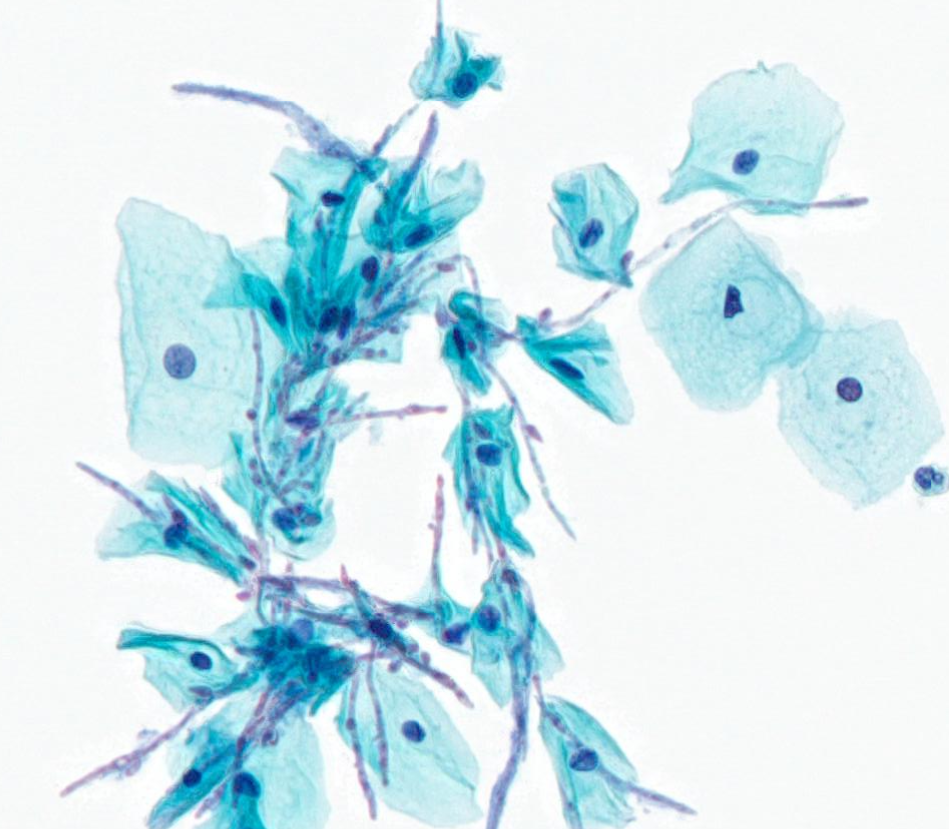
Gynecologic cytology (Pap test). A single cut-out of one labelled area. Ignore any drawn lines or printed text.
The finding here is fungal organisms morphologically consistent with Candida spp.